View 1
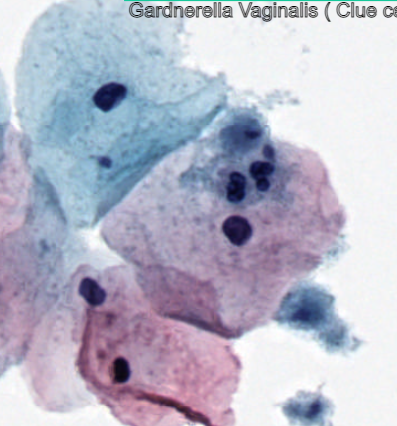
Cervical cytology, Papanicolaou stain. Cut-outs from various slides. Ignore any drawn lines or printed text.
Seen here: Gardnerella vaginalis (category: organism).
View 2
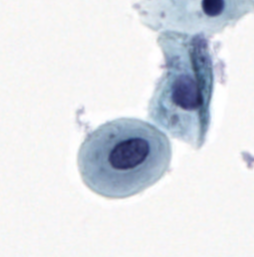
This shows parabasal cell(s).
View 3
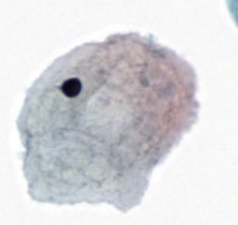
Seen here: superficial squamous cell(s) (category: normal cellular component).